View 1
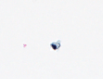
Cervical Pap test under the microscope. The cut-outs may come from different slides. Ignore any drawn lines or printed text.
This shows polymorphonuclear neutrophil(s).
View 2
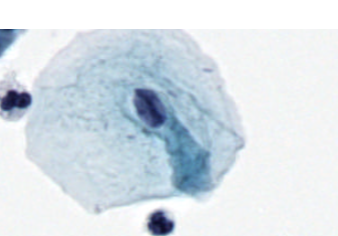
Read as intermediate squamous cell(s).
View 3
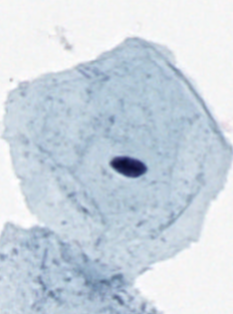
Seen here: superficial squamous cell(s) (category: normal cellular component).
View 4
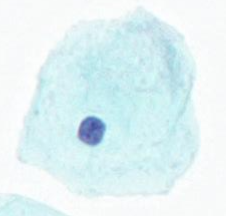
This shows intermediate squamous cell(s).
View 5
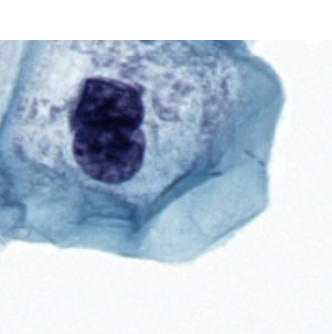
LSIL. Category: epithelial cell abnormality, squamous.
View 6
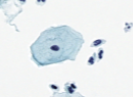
Read as intermediate squamous cell(s).